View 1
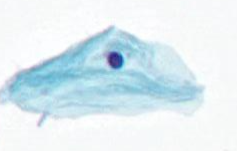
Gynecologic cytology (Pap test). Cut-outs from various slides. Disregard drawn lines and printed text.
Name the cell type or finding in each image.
Interpretation: superficial squamous cell(s).
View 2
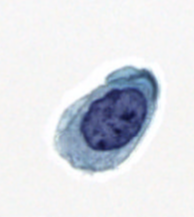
High-grade squamous intraepithelial lesion (HSIL). Category: epithelial cell abnormality, squamous.